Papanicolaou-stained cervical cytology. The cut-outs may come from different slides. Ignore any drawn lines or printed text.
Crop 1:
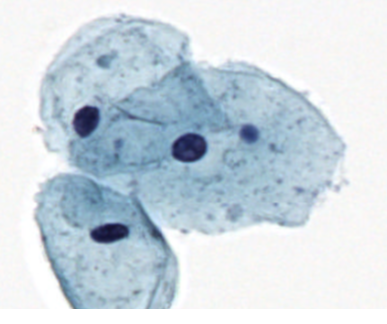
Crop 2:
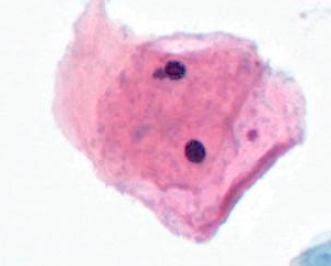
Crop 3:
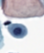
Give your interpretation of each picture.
Crop 1: intermediate squamous cell(s)
Crop 2: superficial squamous cell(s)
Crop 3: squamous metaplasia